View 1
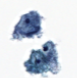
Cervical Pap test under the microscope.
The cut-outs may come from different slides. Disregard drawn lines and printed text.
This shows shift in flora suggestive of bacterial vaginosis.
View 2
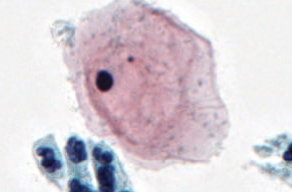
Superficial squamous cell(s).
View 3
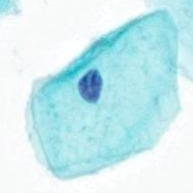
Interpretation: intermediate squamous cell(s).
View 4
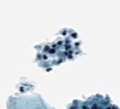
Read as neutrophil(s).